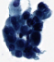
Pap test, light microscopy.
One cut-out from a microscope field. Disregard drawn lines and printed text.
Read as atypical endocervical cells, NOS.